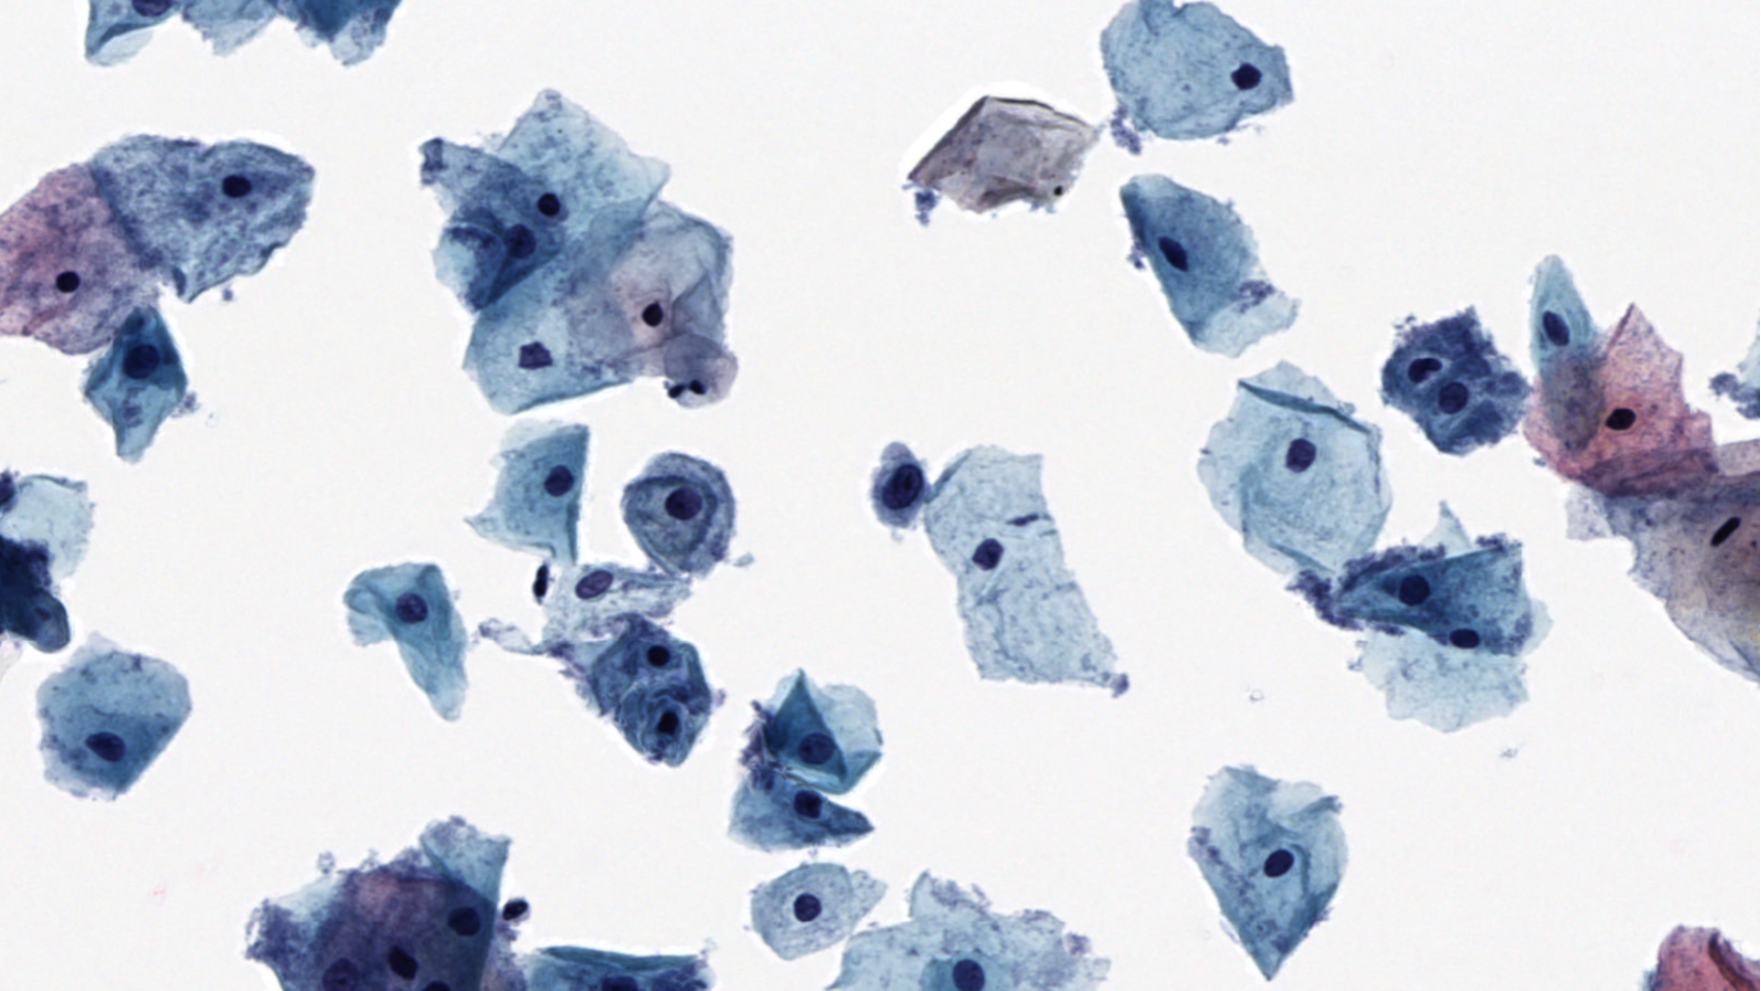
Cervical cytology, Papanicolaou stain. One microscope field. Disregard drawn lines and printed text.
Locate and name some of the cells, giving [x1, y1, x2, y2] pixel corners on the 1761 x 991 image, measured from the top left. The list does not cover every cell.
Gardnerella vaginalis (shift in flora suggestive of bacterial vaginosis) at [0, 112, 325, 358]
Gardnerella vaginalis (shift in flora suggestive of bacterial vaginosis) at [1295, 536, 1536, 674]
Gardnerella vaginalis (shift in flora suggestive of bacterial vaginosis) at [1380, 292, 1546, 468]